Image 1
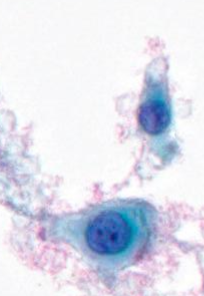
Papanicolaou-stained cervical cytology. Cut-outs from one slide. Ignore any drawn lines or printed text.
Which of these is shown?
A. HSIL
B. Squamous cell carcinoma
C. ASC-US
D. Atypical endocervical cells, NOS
A. HSIL
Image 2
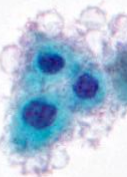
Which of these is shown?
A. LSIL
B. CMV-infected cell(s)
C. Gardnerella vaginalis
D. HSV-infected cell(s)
A. LSIL